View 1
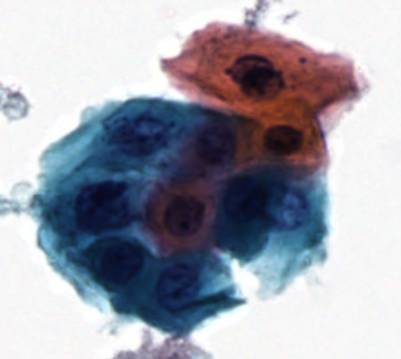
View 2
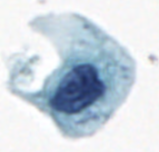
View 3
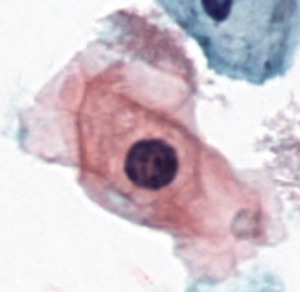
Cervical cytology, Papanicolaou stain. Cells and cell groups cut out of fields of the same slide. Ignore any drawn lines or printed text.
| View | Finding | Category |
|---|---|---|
| 1 | ASC-H | epithelial cell abnormality, squamous |
| 2 | ASC-H | epithelial cell abnormality, squamous |
| 3 | atypical squamous cells of undetermined significance (ASC-US) | epithelial cell abnormality, squamous |